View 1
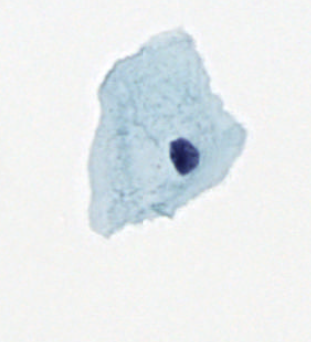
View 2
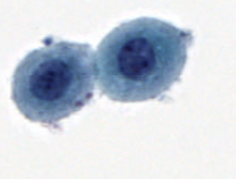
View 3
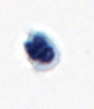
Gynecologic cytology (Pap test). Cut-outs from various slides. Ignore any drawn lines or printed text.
View 1: intermediate squamous cell(s)
View 2: parabasal cell(s)
View 3: polymorphonuclear neutrophil(s)